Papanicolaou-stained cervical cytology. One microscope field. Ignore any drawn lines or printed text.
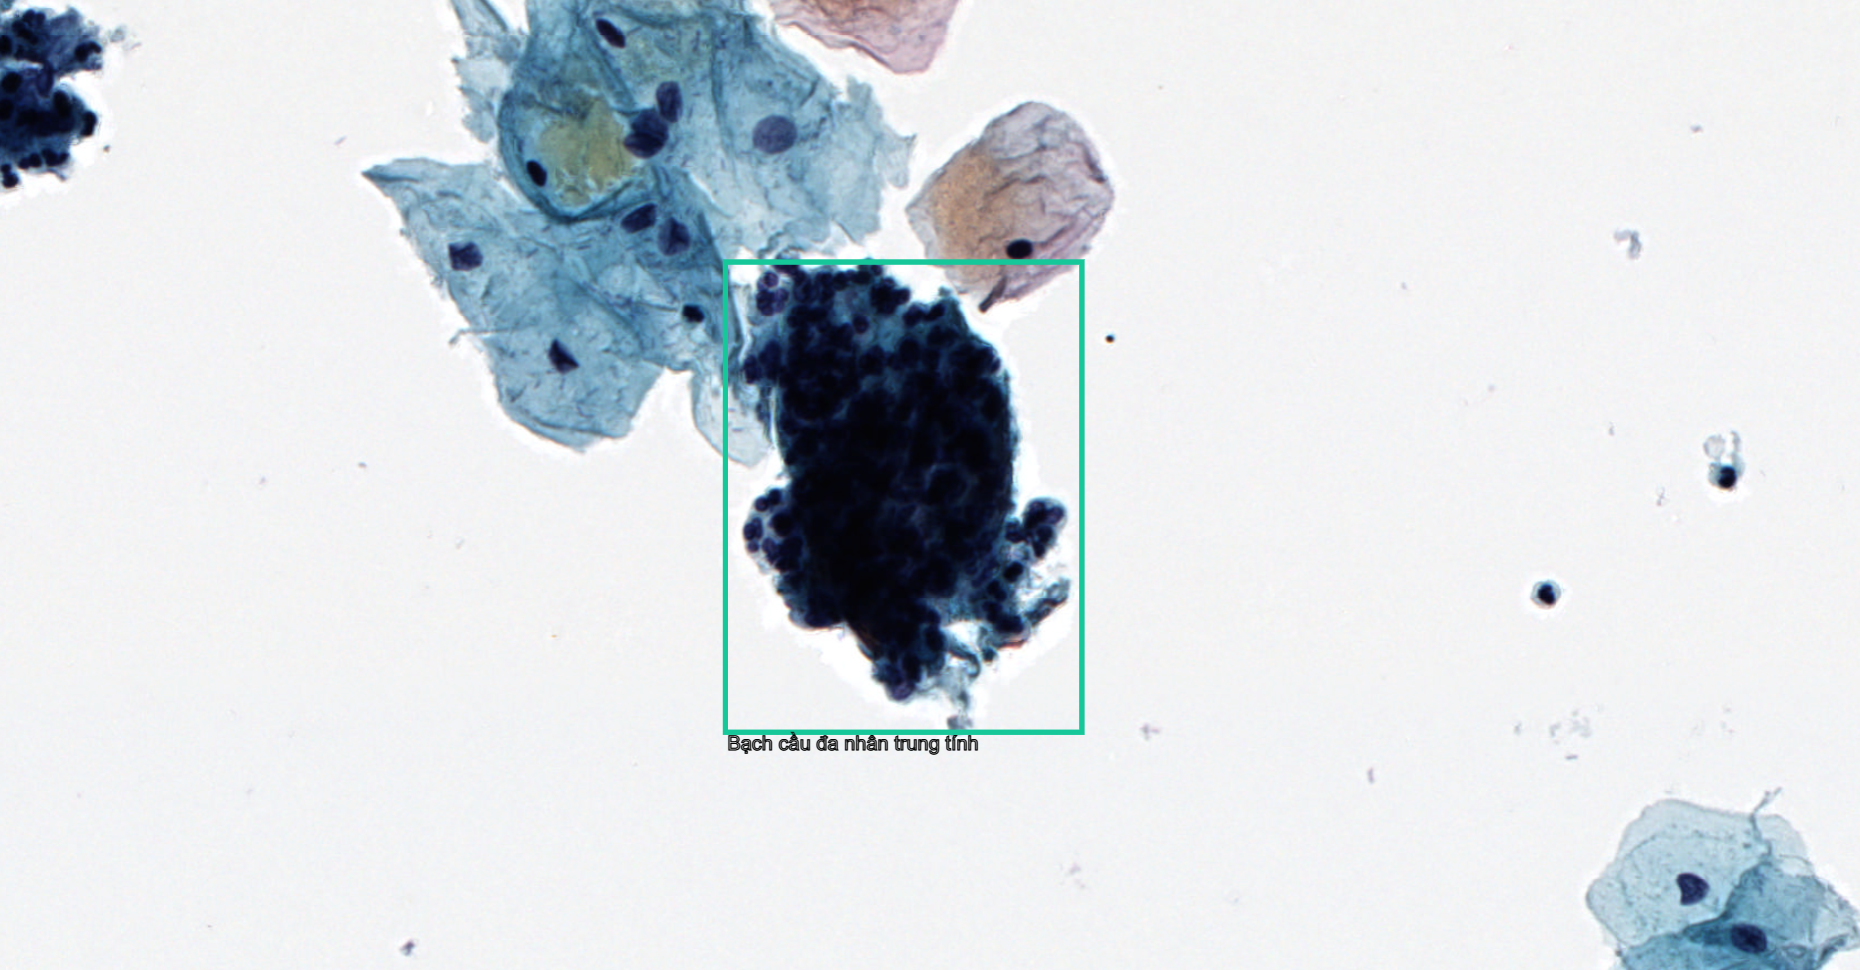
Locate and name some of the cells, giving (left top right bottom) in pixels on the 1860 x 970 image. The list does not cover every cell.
1. Intermediate squamous cell(s): (389 170 693 448)
2. Intermediate squamous cell(s): (642 30 916 262)
3. Neutrophil(s): (725 262 1082 732)
4. Intermediate squamous cell(s): (1566 778 1847 970)